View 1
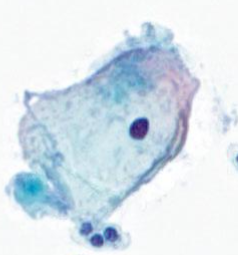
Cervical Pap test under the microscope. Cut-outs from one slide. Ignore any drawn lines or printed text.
Read as superficial squamous cell(s).
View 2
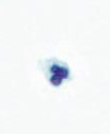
Neutrophil(s).
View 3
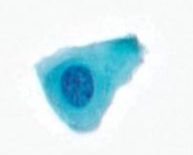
Interpretation: squamous metaplasia.
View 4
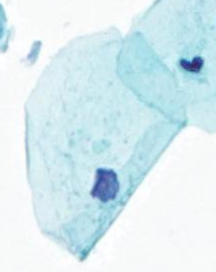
This shows intermediate squamous cell(s).
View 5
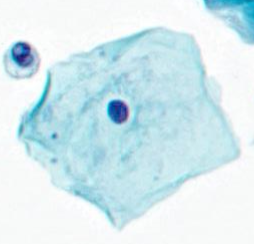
Seen here: superficial squamous cell(s) (category: normal cellular component).